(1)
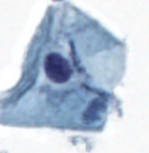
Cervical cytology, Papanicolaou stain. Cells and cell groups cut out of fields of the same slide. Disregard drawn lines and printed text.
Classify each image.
This shows intermediate squamous cell(s).
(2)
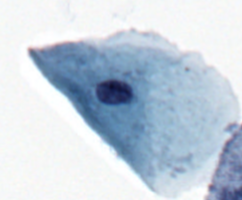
Seen here: intermediate squamous cell(s) (category: normal cellular component).
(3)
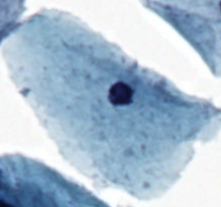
Interpretation: superficial squamous cell(s).